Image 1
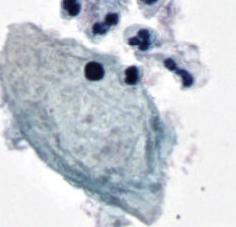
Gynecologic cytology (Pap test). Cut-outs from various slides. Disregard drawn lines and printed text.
Interpretation: superficial squamous cell(s).
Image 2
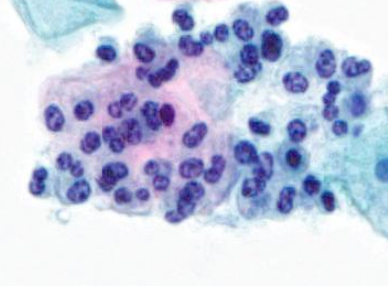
The finding here is neutrophil(s).
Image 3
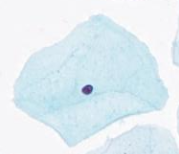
Seen here: intermediate squamous cell(s) (category: normal cellular component).
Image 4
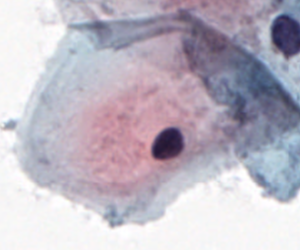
Superficial squamous cell(s).
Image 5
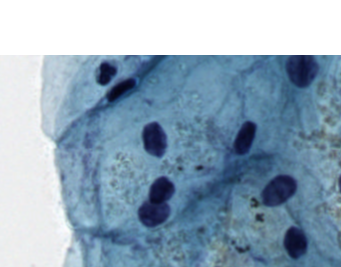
Read as intermediate squamous cell(s).
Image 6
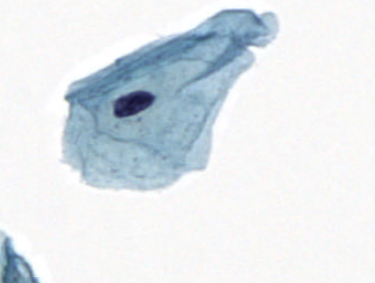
Intermediate squamous cell(s).
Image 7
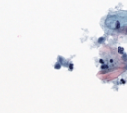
Interpretation: Trichomonas vaginalis.
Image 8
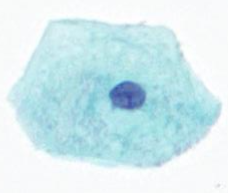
Read as intermediate squamous cell(s).